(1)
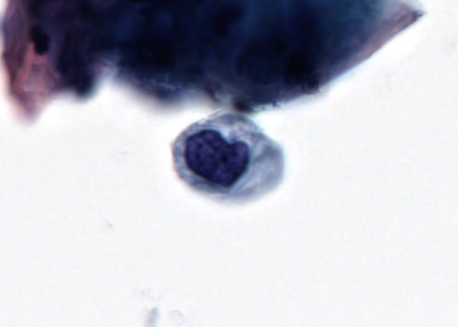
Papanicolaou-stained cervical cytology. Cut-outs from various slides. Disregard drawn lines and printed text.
{"finding": "HSIL", "category": "epithelial cell abnormality, squamous"}
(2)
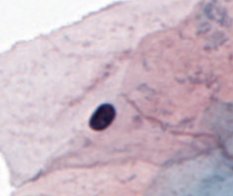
{"finding": "superficial squamous cell(s)", "category": "normal cellular component"}
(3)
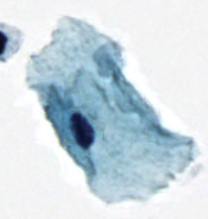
{"finding": "intermediate squamous cell(s)", "category": "normal cellular component"}
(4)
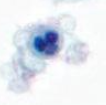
{"finding": "neutrophil(s)"}
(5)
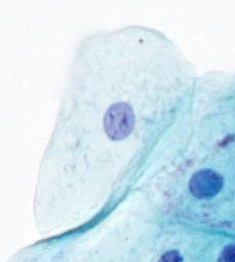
{"finding": "intermediate squamous cell(s)", "category": "normal cellular component"}